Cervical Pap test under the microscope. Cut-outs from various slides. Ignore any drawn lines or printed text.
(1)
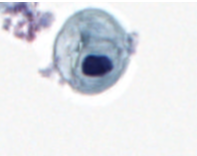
ASC-H. Category: epithelial cell abnormality, squamous.
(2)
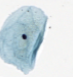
Superficial squamous cell(s). Category: normal cellular component.
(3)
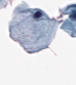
The finding here is intermediate squamous cell(s).
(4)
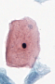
The finding here is superficial squamous cell(s).
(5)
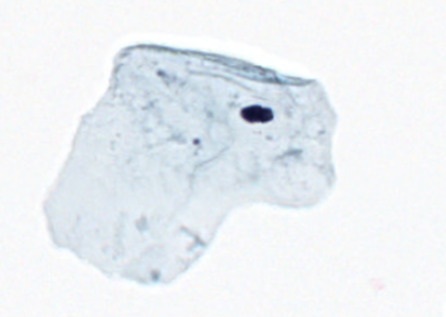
Superficial squamous cell(s). Category: normal cellular component.
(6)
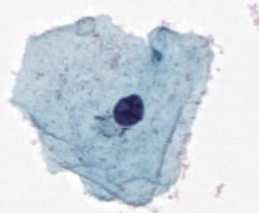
The finding here is intermediate squamous cell(s).
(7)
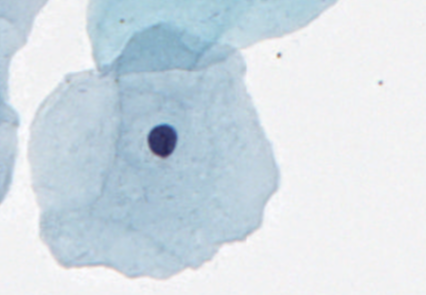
Seen here: intermediate squamous cell(s) (category: normal cellular component).
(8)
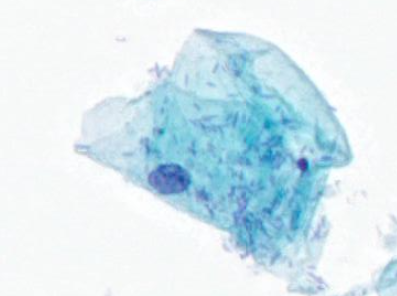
This shows intermediate squamous cell(s).